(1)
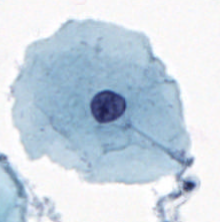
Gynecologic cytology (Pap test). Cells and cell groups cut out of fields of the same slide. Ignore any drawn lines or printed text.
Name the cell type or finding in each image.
This shows intermediate squamous cell(s).
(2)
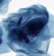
Read as low-grade squamous intraepithelial lesion (LSIL).
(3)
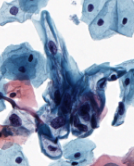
Low-grade squamous intraepithelial lesion (LSIL).
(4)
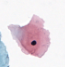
The finding here is superficial squamous cell(s).
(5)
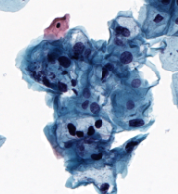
Low-grade squamous intraepithelial lesion (LSIL). Category: epithelial cell abnormality, squamous.
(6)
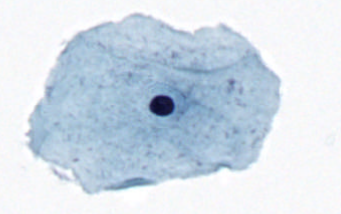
This shows superficial squamous cell(s).
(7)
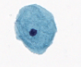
Interpretation: intermediate squamous cell(s).
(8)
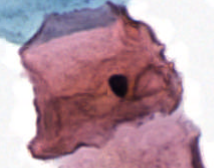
Read as superficial squamous cell(s).